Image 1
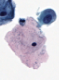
Cervical Pap test under the microscope.
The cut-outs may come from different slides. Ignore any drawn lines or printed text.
Superficial squamous cell(s).
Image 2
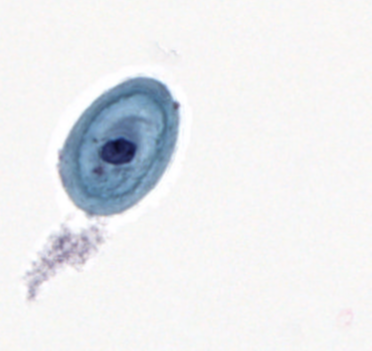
Read as ASC-US.
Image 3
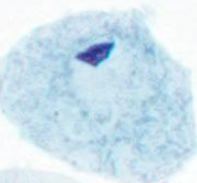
Read as superficial squamous cell(s).
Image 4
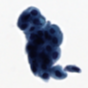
Seen here: squamous metaplasia (category: non-neoplastic finding).
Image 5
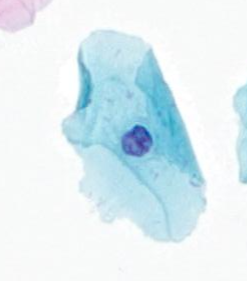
Seen here: intermediate squamous cell(s) (category: normal cellular component).